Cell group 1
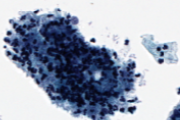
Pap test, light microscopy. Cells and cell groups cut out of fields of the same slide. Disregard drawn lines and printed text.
This shows neutrophil(s).
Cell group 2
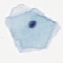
Intermediate squamous cell(s). Category: normal cellular component.
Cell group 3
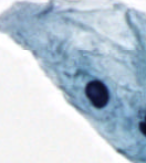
This shows superficial squamous cell(s).